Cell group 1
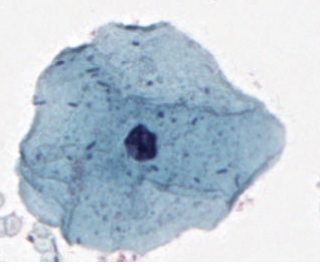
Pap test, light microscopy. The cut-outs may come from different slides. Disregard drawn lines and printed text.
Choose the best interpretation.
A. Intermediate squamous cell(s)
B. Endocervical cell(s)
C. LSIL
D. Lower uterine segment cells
A. Intermediate squamous cell(s)
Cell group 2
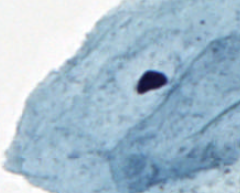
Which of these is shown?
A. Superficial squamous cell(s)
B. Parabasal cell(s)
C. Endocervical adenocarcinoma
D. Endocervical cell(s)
A. Superficial squamous cell(s)